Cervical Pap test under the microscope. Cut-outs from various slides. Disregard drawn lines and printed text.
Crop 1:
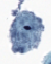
{"finding": "Gardnerella vaginalis", "category": "organism"}
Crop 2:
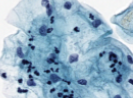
{"finding": "intermediate squamous cell(s)", "category": "normal cellular component"}